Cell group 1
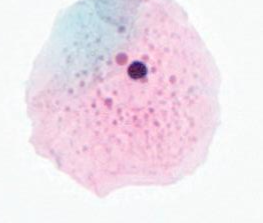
Papanicolaou-stained cervical cytology.
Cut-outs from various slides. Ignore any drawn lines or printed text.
Read as superficial squamous cell(s).
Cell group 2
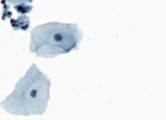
Read as intermediate squamous cell(s).
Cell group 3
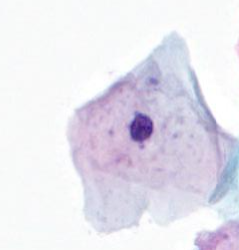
The finding here is superficial squamous cell(s).
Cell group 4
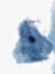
This shows Gardnerella vaginalis.
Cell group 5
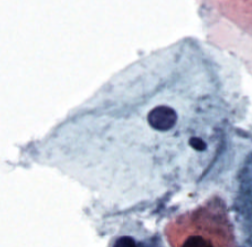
Seen here: intermediate squamous cell(s) (category: normal cellular component).
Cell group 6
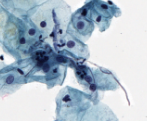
Seen here: fungal organisms morphologically consistent with Candida spp. (category: organism).
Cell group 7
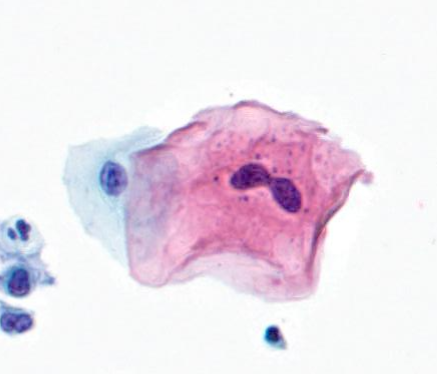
ASC-US.
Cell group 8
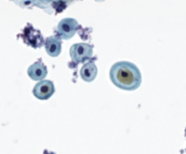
Parabasal cell(s).